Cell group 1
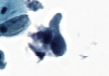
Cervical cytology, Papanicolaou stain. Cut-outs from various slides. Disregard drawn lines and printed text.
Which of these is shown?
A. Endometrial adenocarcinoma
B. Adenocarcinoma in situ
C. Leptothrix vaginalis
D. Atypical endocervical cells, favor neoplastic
D. Atypical endocervical cells, favor neoplastic
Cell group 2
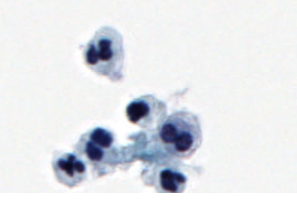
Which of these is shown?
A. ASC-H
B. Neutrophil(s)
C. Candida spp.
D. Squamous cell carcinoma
B. Neutrophil(s)